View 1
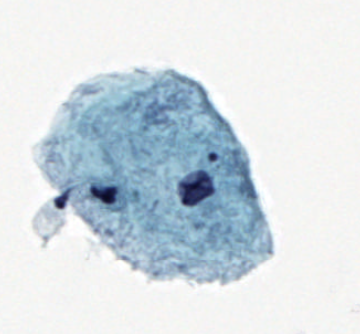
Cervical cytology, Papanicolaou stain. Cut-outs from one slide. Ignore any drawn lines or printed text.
Seen here: intermediate squamous cell(s) (category: normal cellular component).
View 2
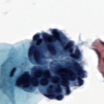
Endocervical cell(s). Category: normal cellular component.